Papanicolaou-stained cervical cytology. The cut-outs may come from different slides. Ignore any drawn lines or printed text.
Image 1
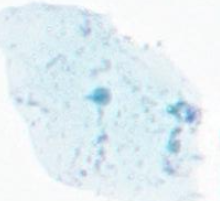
Interpretation: shift in flora suggestive of bacterial vaginosis.
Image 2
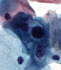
LSIL. Category: epithelial cell abnormality, squamous.
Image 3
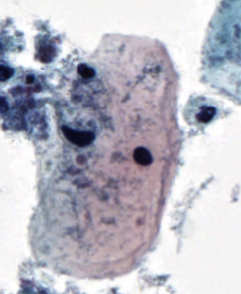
Seen here: superficial squamous cell(s) (category: normal cellular component).
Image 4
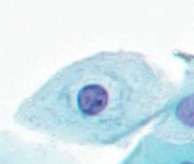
Seen here: intermediate squamous cell(s) (category: normal cellular component).
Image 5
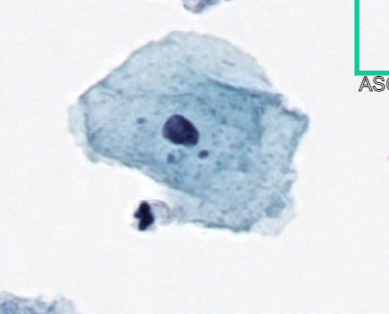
Seen here: intermediate squamous cell(s) (category: normal cellular component).
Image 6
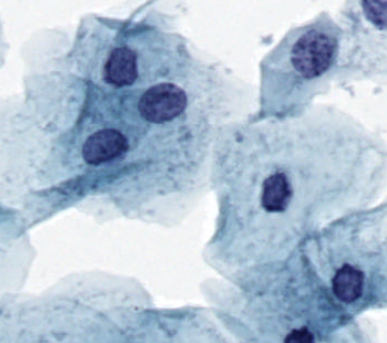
Intermediate squamous cell(s). Category: normal cellular component.